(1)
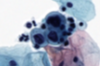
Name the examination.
Cervical Pap test under the microscope.
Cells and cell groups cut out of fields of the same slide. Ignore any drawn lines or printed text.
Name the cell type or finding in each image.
Read as high-grade squamous intraepithelial lesion (HSIL).
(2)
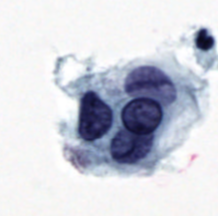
High-grade squamous intraepithelial lesion (HSIL). Category: epithelial cell abnormality, squamous.